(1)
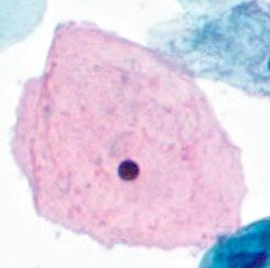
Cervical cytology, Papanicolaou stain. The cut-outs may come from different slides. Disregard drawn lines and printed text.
{"finding": "superficial squamous cell(s)", "category": "normal cellular component"}
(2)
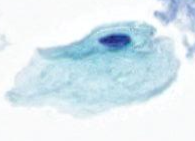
{"finding": "superficial squamous cell(s)", "category": "normal cellular component"}
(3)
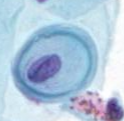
{"finding": "ASC-US", "category": "epithelial cell abnormality, squamous"}
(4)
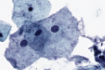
{"finding": "Gardnerella vaginalis", "category": "organism"}
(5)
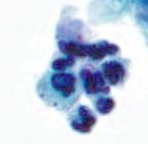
{"finding": "neutrophil(s)"}